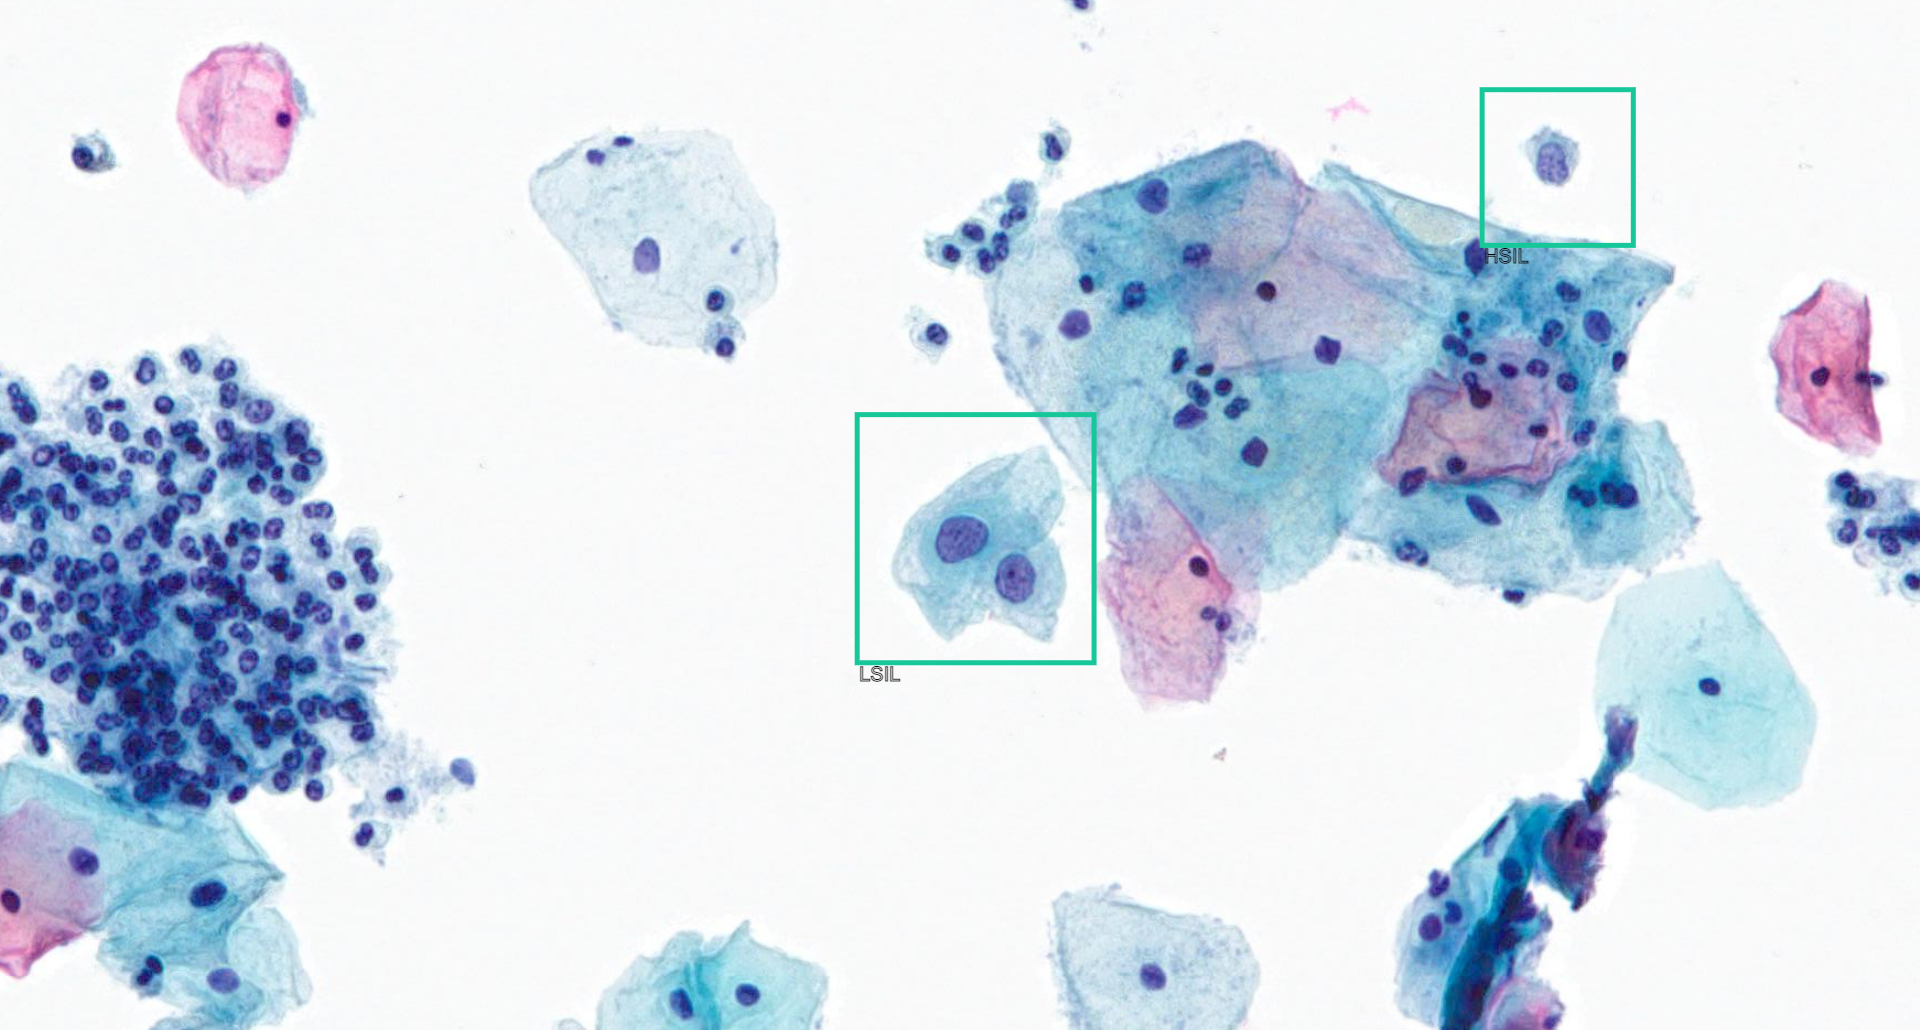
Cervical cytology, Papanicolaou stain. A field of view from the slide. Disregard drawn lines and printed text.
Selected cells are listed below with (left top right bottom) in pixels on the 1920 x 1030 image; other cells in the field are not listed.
- (13 320 471 850): neutrophil(s)
- (131 2 354 241): superficial squamous cell(s)
- (485 101 828 406): intermediate squamous cell(s)
- (857 415 1094 663): LSIL
- (1559 554 1852 825): superficial squamous cell(s)
- (1735 245 1909 491): superficial squamous cell(s)